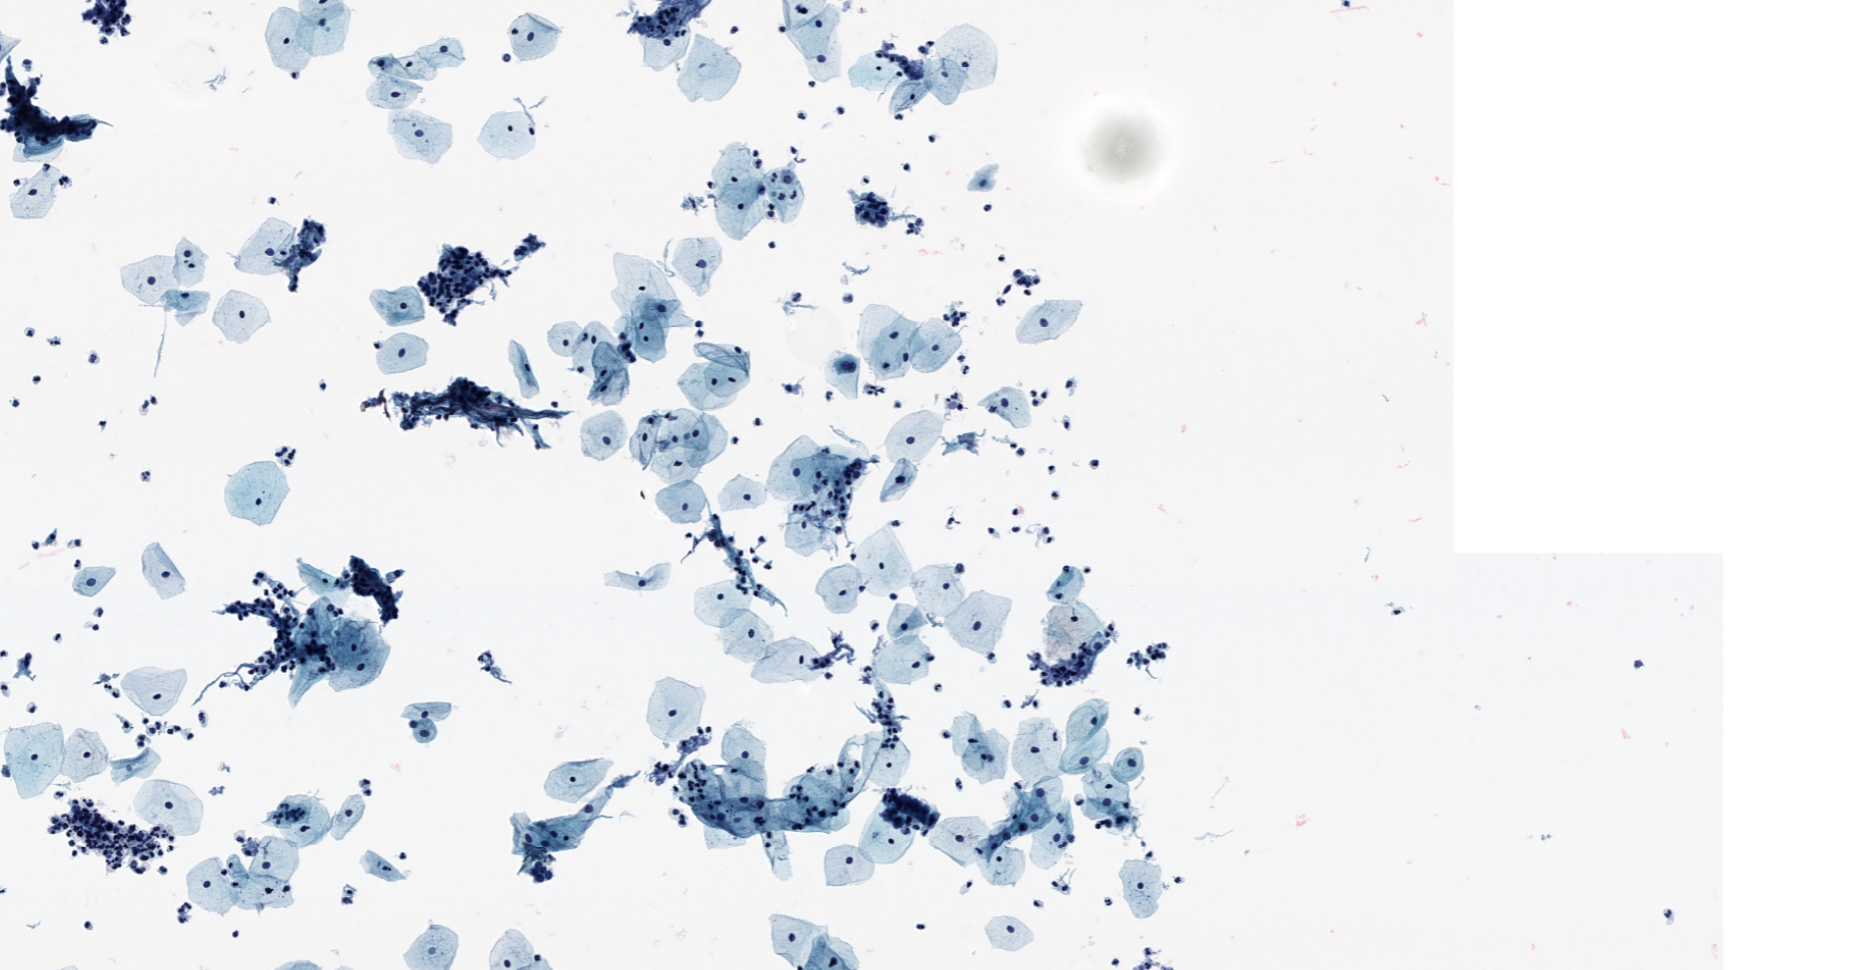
Papanicolaou-stained cervical cytology.
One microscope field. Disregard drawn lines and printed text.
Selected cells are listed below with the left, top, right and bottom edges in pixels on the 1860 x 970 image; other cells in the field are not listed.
- left=977, top=234, right=1042, bottom=311: polymorphonuclear neutrophil(s)